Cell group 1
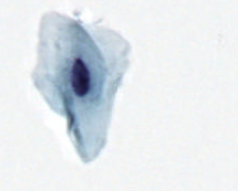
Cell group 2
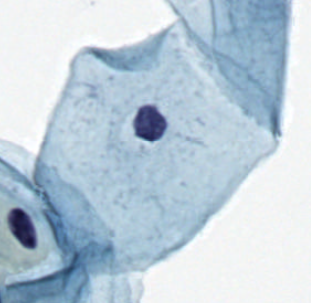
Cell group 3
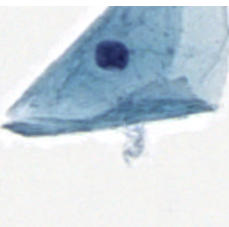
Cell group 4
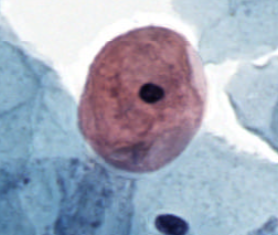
Papanicolaou-stained cervical cytology.
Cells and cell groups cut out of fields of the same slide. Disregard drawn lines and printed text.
{"cell_group_1": "superficial squamous cell(s)", "cell_group_2": "intermediate squamous cell(s)", "cell_group_3": "intermediate squamous cell(s)", "cell_group_4": "superficial squamous cell(s)"}